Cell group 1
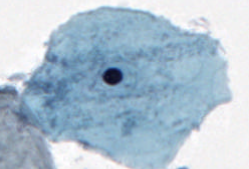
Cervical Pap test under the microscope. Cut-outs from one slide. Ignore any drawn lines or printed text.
Seen here: superficial squamous cell(s) (category: normal cellular component).
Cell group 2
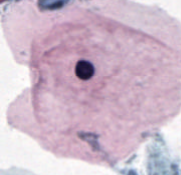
Interpretation: superficial squamous cell(s).
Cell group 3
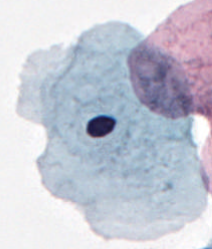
Interpretation: superficial squamous cell(s).
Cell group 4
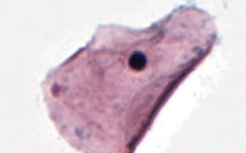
The finding here is superficial squamous cell(s).
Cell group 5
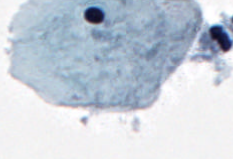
Interpretation: superficial squamous cell(s).
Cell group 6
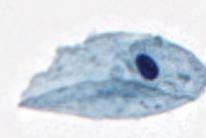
This shows superficial squamous cell(s).